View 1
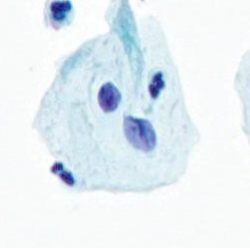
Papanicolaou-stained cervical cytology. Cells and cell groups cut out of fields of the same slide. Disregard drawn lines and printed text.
Intermediate squamous cell(s). Category: normal cellular component.
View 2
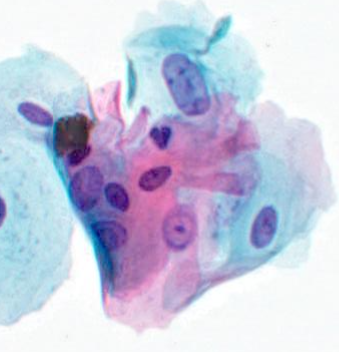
Atypical squamous cells of undetermined significance (ASC-US).
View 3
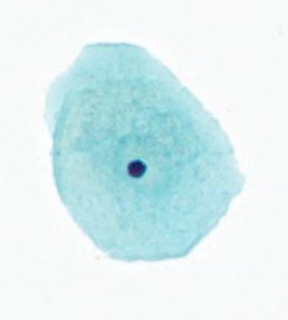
Superficial squamous cell(s). Category: normal cellular component.
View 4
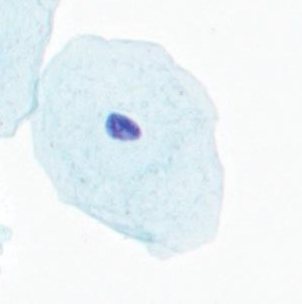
Seen here: intermediate squamous cell(s) (category: normal cellular component).
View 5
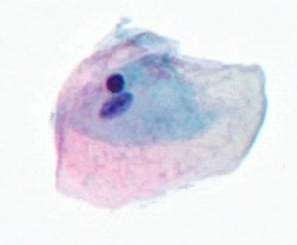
Read as superficial squamous cell(s).